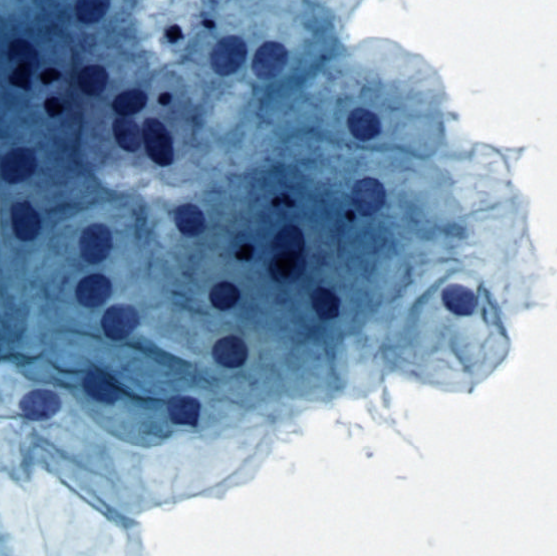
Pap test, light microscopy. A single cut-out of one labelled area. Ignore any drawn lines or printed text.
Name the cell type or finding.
Interpretation: intermediate squamous cell(s).